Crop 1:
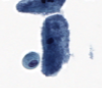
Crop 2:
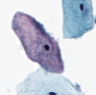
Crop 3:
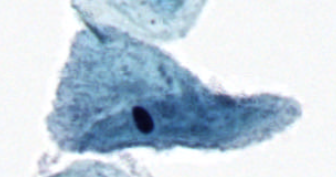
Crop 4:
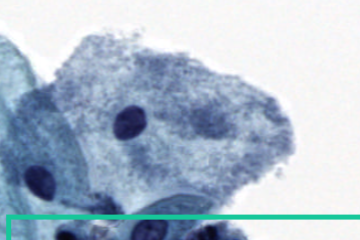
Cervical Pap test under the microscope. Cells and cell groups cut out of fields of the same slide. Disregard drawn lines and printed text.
Crop 1: Gardnerella vaginalis (shift in flora suggestive of bacterial vaginosis)
Crop 2: Gardnerella vaginalis (shift in flora suggestive of bacterial vaginosis)
Crop 3: Gardnerella vaginalis (shift in flora suggestive of bacterial vaginosis)
Crop 4: Gardnerella vaginalis (shift in flora suggestive of bacterial vaginosis)